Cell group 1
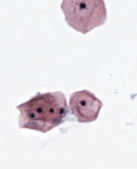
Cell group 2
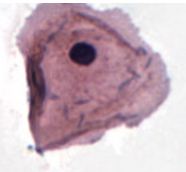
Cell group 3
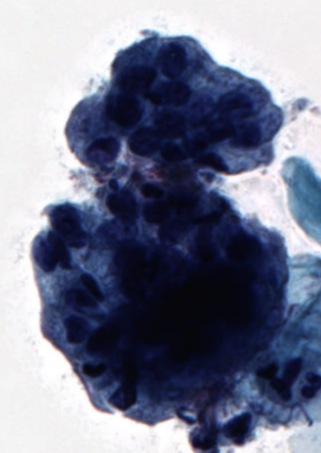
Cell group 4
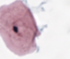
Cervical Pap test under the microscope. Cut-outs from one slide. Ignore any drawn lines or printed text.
Cell group 1: superficial squamous cell(s)
Cell group 2: superficial squamous cell(s)
Cell group 3: endometrial cells
Cell group 4: superficial squamous cell(s)